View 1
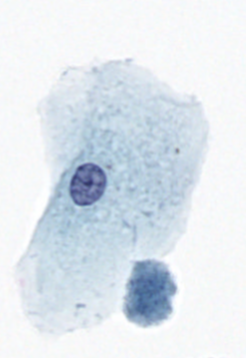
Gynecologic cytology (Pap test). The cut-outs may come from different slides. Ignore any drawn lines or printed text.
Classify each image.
Read as intermediate squamous cell(s).
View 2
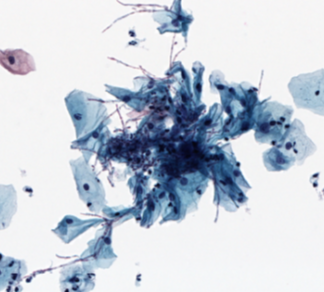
Interpretation: fungal organisms morphologically consistent with Candida spp.
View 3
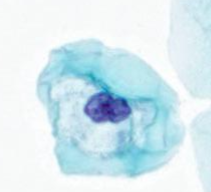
Seen here: LSIL (category: epithelial cell abnormality, squamous).
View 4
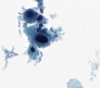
Seen here: LSIL (category: epithelial cell abnormality, squamous).
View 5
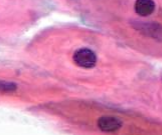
Interpretation: superficial squamous cell(s).
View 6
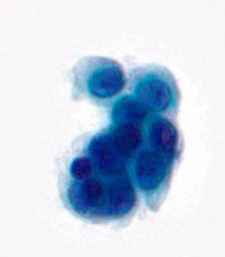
HSIL. Category: epithelial cell abnormality, squamous.